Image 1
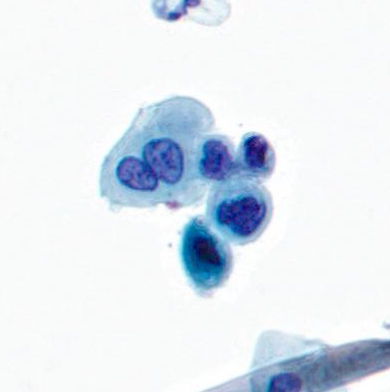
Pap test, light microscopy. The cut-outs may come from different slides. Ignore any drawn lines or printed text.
Finding: ASC-H
Category: epithelial cell abnormality, squamous
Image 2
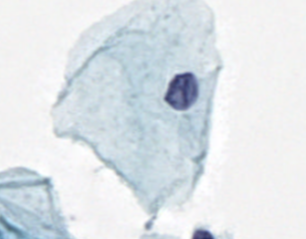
Finding: intermediate squamous cell(s)
Category: normal cellular component
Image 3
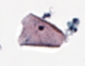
Finding: superficial squamous cell(s)
Category: normal cellular component
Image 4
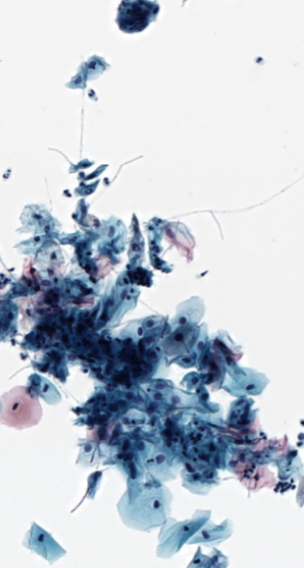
Finding: Candida spp.
Category: organism
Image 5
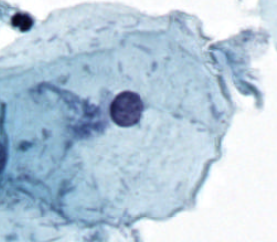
Finding: intermediate squamous cell(s)
Category: normal cellular component